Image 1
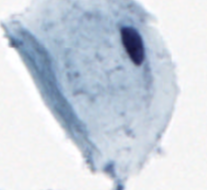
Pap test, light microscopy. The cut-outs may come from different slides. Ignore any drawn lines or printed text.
This shows superficial squamous cell(s).
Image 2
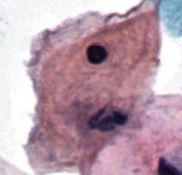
This shows superficial squamous cell(s).
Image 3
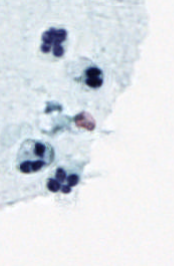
This shows neutrophil(s).